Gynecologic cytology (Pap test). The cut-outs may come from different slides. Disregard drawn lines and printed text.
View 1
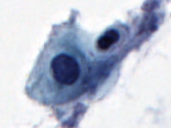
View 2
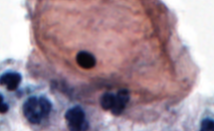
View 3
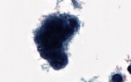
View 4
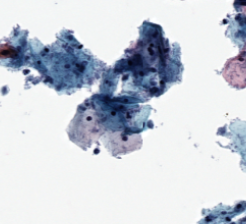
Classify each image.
View 1: parabasal cell(s)
View 2: superficial squamous cell(s)
View 3: atypical glandular cells, not otherwise specified (AGC-NOS)
View 4: shift in flora suggestive of bacterial vaginosis